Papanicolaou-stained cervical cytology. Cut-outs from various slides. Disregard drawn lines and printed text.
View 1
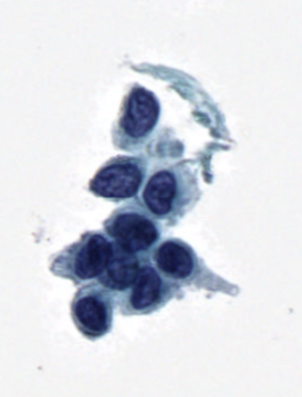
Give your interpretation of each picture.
Seen here: HSIL (category: epithelial cell abnormality, squamous).
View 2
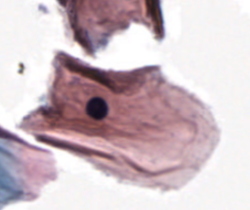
Read as superficial squamous cell(s).
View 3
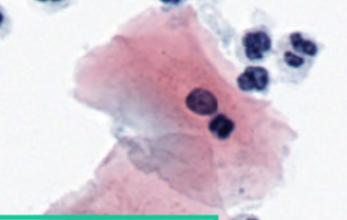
Superficial squamous cell(s). Category: normal cellular component.
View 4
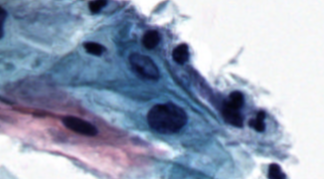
Read as atypical squamous cells of undetermined significance (ASC-US).
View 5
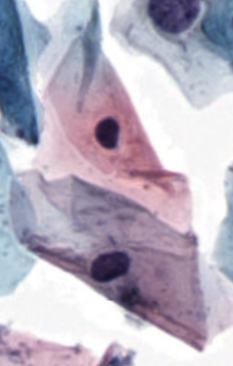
This shows superficial squamous cell(s).